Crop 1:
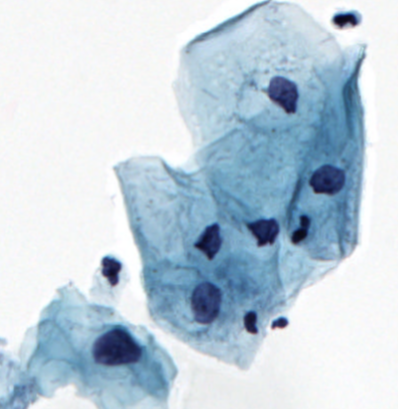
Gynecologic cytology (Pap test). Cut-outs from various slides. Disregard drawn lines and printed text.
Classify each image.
Intermediate squamous cell(s).
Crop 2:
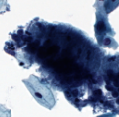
This shows endocervical glandular cell(s).
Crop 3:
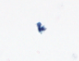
Polymorphonuclear neutrophil(s).
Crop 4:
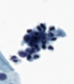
Interpretation: polymorphonuclear neutrophil(s).